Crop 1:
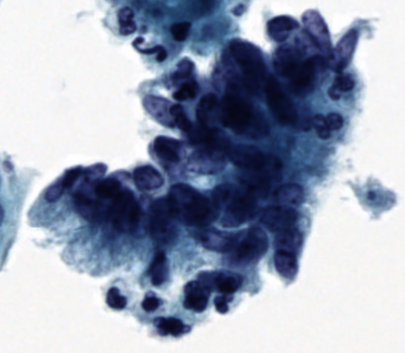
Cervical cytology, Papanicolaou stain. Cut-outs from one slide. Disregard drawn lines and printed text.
Finding: endocervical glandular cell(s)
Category: normal cellular component
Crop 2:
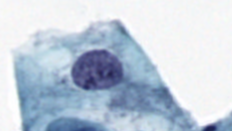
Finding: intermediate squamous cell(s)
Category: normal cellular component
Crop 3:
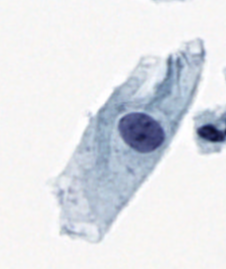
Finding: intermediate squamous cell(s)
Category: normal cellular component
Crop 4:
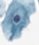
Finding: squamous cell(s) with a perinuclear halo
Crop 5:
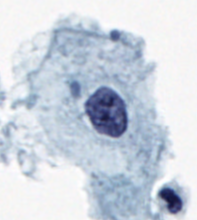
Finding: squamous cell(s) with repair
Category: non-neoplastic finding